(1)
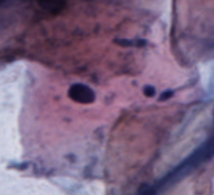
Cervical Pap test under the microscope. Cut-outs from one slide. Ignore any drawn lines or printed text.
Seen here: superficial squamous cell(s) (category: normal cellular component).
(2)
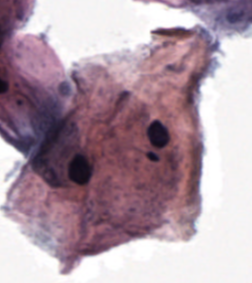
Read as superficial squamous cell(s).
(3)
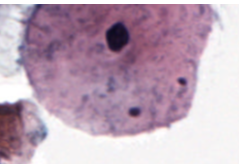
Superficial squamous cell(s).
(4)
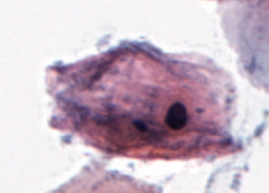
This shows superficial squamous cell(s).
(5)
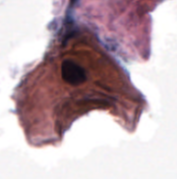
Seen here: superficial squamous cell(s) (category: normal cellular component).